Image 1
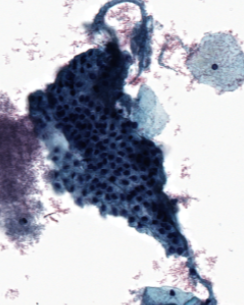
Cervical Pap test under the microscope.
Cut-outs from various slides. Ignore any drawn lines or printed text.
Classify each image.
The finding here is endocervical glandular cell(s).
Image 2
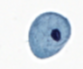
Intermediate squamous cell(s).
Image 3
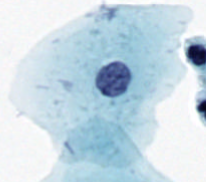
Interpretation: intermediate squamous cell(s).
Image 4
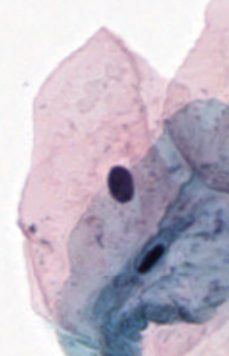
Seen here: superficial squamous cell(s) (category: normal cellular component).
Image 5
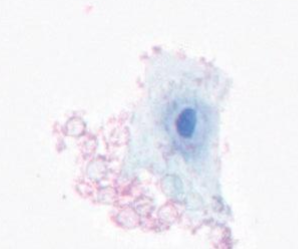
This shows intermediate squamous cell(s).
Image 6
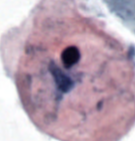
This shows superficial squamous cell(s).
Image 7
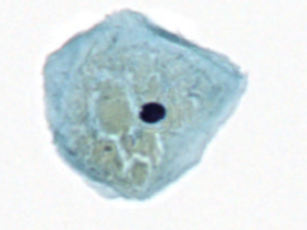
Seen here: superficial squamous cell(s) (category: normal cellular component).
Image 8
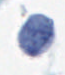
This shows lymphocyte(s).